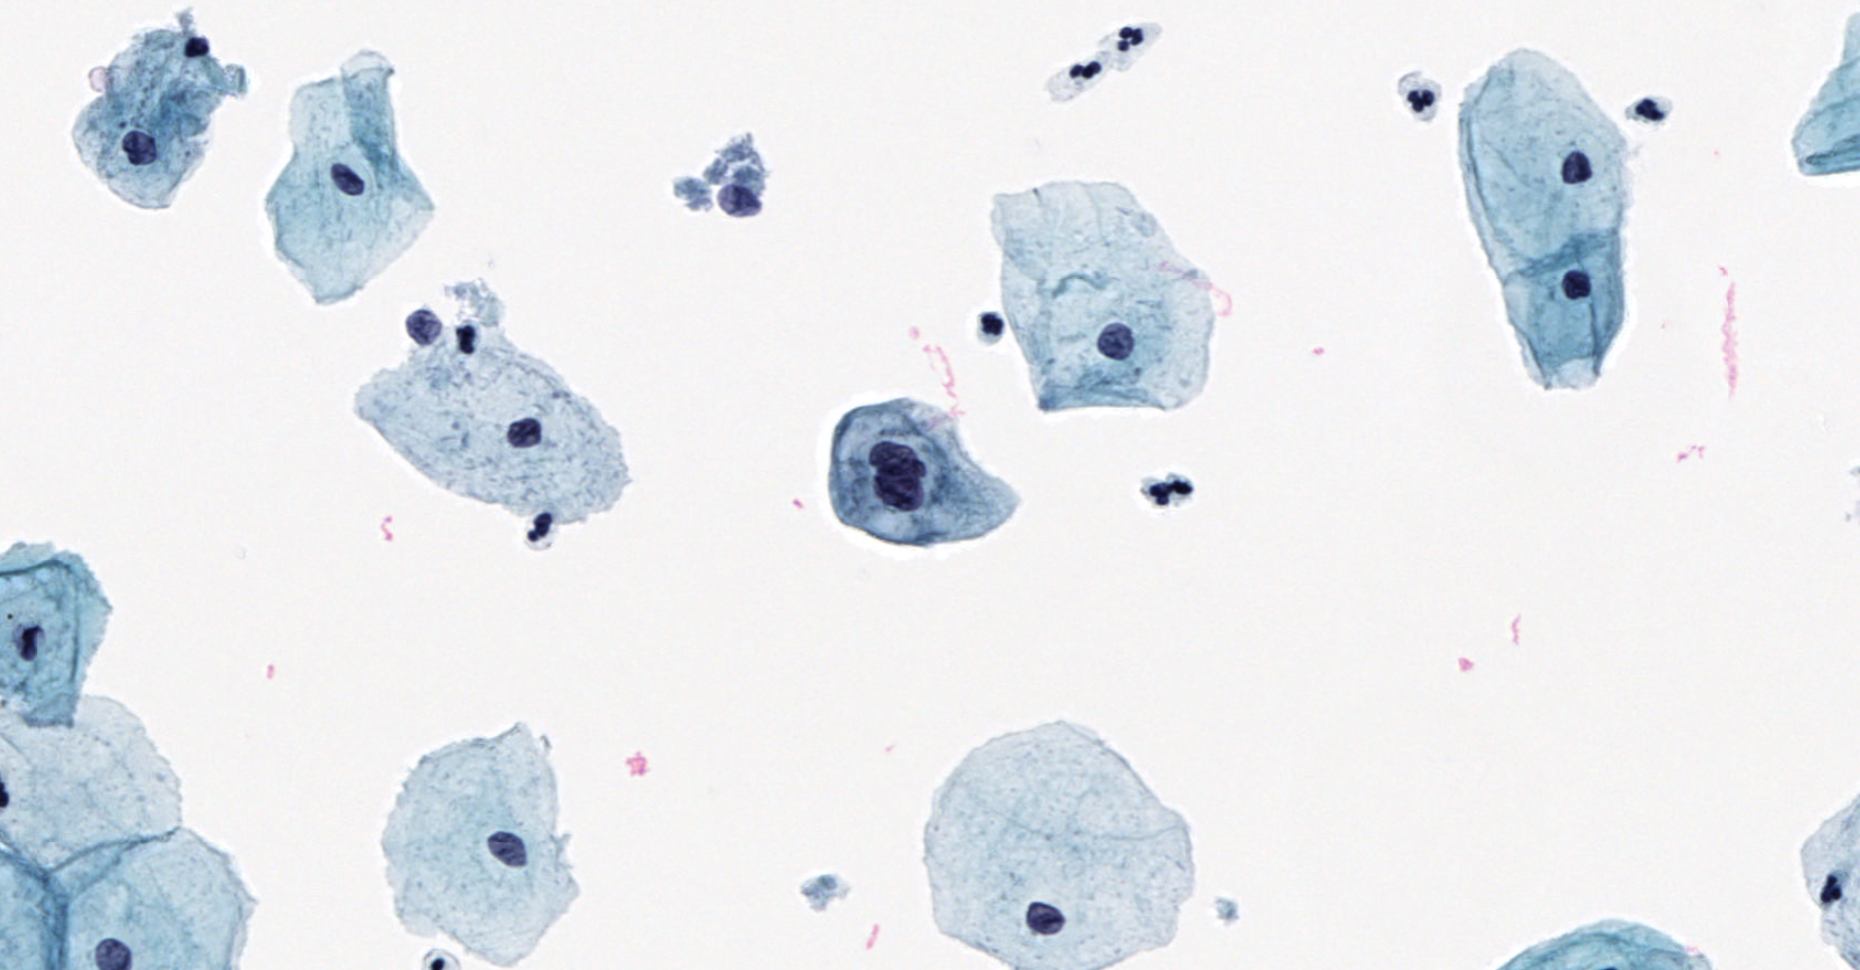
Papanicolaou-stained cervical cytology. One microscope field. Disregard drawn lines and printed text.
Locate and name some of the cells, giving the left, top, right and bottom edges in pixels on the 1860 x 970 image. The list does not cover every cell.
Intermediate squamous cell(s) at left=0, top=534, right=293, bottom=970
Intermediate squamous cell(s) at left=54, top=0, right=260, bottom=224
Intermediate squamous cell(s) at left=266, top=56, right=468, bottom=324
Intermediate squamous cell(s) at left=360, top=696, right=656, bottom=969
Intermediate squamous cell(s) at left=371, top=285, right=693, bottom=545
ASC-US at left=767, top=355, right=1077, bottom=608
Intermediate squamous cell(s) at left=1361, top=36, right=1683, bottom=383